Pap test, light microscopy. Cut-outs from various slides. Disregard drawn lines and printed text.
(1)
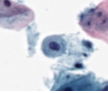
Read as parabasal cell(s).
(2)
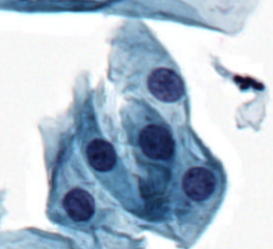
The finding here is squamous metaplasia.
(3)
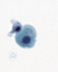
Squamous metaplasia. Category: non-neoplastic finding.
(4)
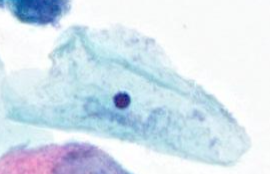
Read as intermediate squamous cell(s).
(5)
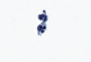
Read as neutrophil(s).
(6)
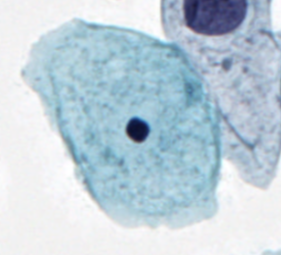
This shows superficial squamous cell(s).